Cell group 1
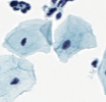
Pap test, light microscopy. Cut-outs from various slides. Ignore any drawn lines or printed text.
Finding: intermediate squamous cell(s)
Category: normal cellular component
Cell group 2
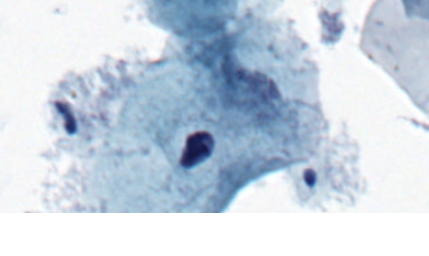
Finding: Gardnerella vaginalis (shift in flora suggestive of bacterial vaginosis)
Category: organism
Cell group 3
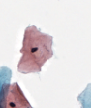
Finding: superficial squamous cell(s)
Category: normal cellular component
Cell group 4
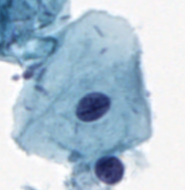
Finding: intermediate squamous cell(s)
Category: normal cellular component
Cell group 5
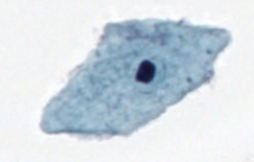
Finding: superficial squamous cell(s)
Category: normal cellular component
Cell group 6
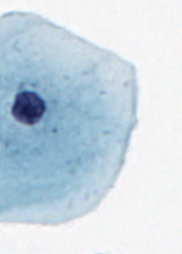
Finding: intermediate squamous cell(s)
Category: normal cellular component
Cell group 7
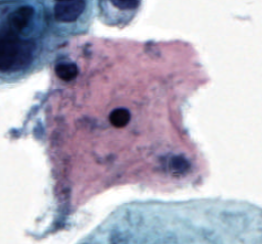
Finding: superficial squamous cell(s)
Category: normal cellular component
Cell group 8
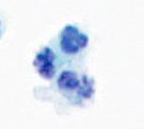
Finding: neutrophil(s)